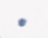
Cervical cytology, Papanicolaou stain.
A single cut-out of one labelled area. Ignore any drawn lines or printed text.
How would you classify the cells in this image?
Trichomonas vaginalis.